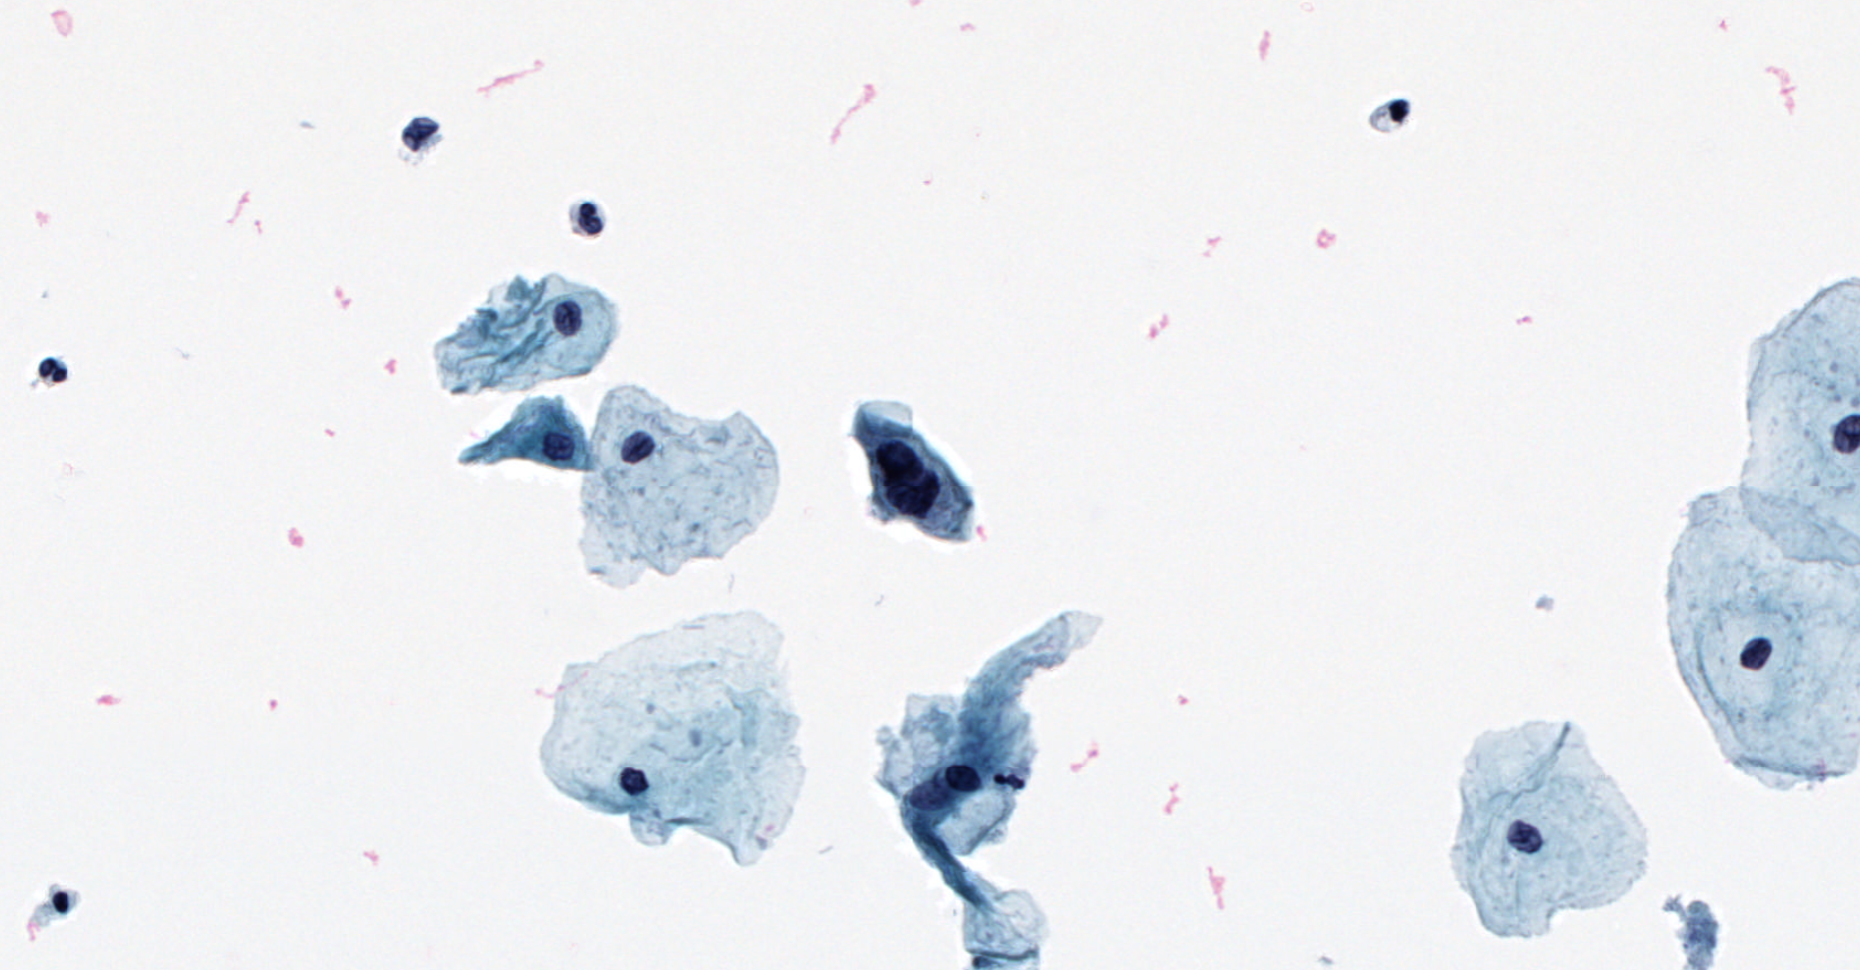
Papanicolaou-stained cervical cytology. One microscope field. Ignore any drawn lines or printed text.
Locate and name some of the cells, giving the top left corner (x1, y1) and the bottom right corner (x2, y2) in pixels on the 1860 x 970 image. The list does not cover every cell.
Intermediate squamous cell(s) at x1=426, y1=250, x2=645, y2=436
Intermediate squamous cell(s) at x1=454, y1=582, x2=837, y2=882
HSIL at x1=758, y1=348, x2=1034, y2=589
Intermediate squamous cell(s) at x1=1379, y1=707, x2=1676, y2=970